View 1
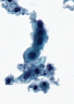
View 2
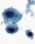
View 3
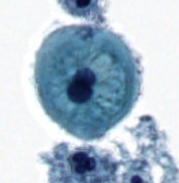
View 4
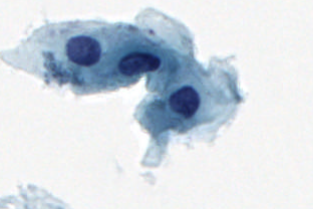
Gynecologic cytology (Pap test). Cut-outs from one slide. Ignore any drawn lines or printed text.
{"view_1": "parabasal cell(s)", "view_2": "parabasal cell(s)", "view_3": "parabasal cell(s)", "view_4": "parabasal cell(s)"}